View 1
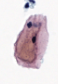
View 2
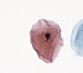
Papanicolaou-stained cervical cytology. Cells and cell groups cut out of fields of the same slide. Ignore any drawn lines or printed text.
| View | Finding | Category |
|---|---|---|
| 1 | superficial squamous cell(s) | normal cellular component |
| 2 | superficial squamous cell(s) | normal cellular component |